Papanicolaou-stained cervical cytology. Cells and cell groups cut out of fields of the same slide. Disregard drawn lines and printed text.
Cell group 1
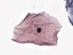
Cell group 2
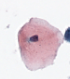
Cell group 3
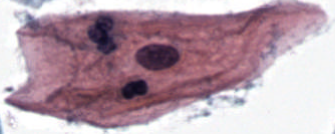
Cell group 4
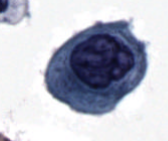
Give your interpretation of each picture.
Cell group 1: superficial squamous cell(s)
Cell group 2: superficial squamous cell(s)
Cell group 3: superficial squamous cell(s)
Cell group 4: ASC-H